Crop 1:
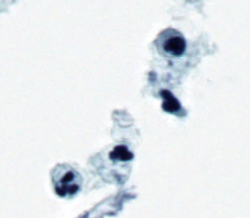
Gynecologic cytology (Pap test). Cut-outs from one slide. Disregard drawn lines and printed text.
This shows polymorphonuclear neutrophil(s).
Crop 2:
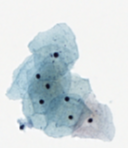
Superficial squamous cell(s). Category: normal cellular component.
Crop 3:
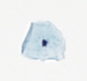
Superficial squamous cell(s). Category: normal cellular component.
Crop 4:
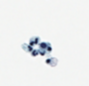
The finding here is polymorphonuclear neutrophil(s).
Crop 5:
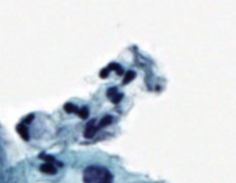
Read as polymorphonuclear neutrophil(s).
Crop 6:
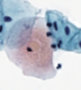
Seen here: superficial squamous cell(s) (category: normal cellular component).